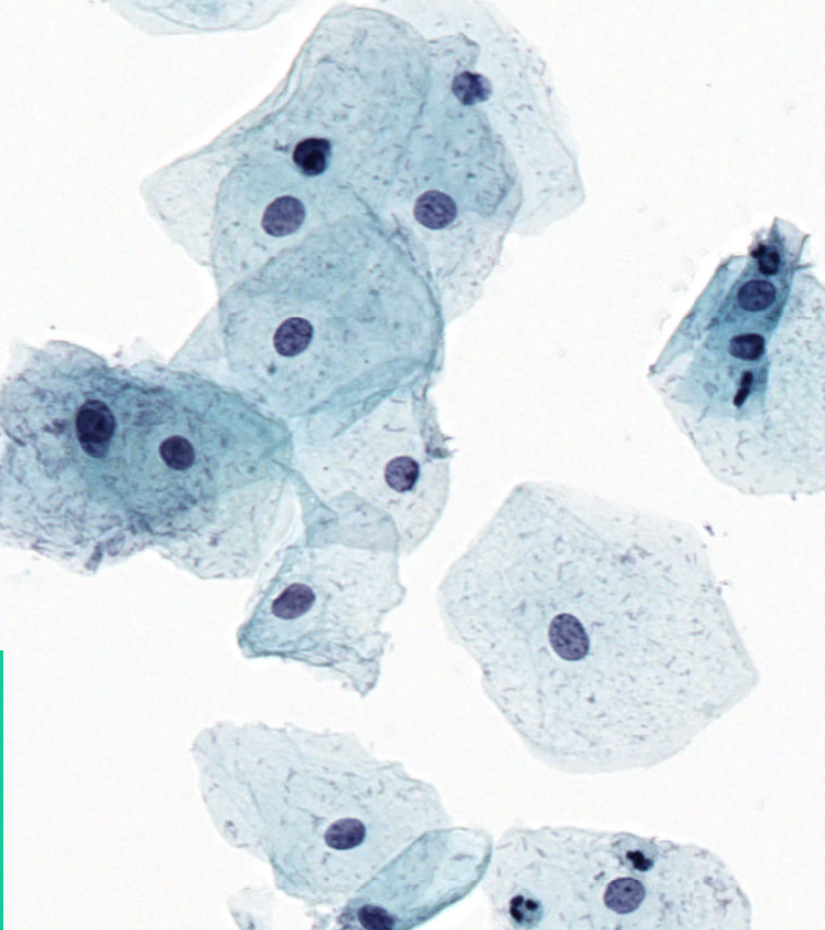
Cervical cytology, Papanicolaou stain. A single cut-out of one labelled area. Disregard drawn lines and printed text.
Intermediate squamous cell(s).